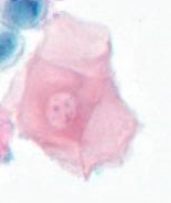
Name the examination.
Cervical cytology, Papanicolaou stain.
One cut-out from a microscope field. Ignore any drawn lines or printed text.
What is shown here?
The finding here is superficial squamous cell(s).